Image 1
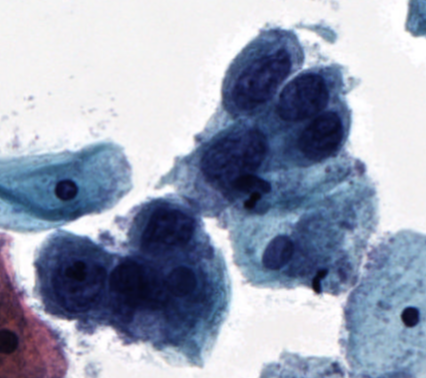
Papanicolaou-stained cervical cytology.
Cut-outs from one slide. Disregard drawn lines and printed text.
Atypical squamous cells, cannot exclude HSIL (ASC-H). Category: epithelial cell abnormality, squamous.
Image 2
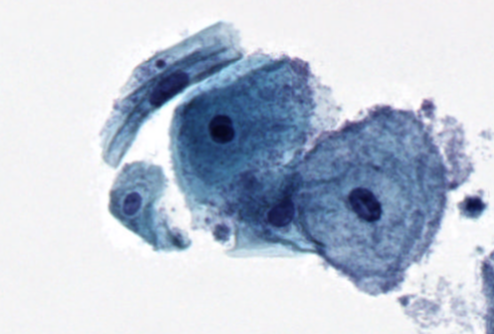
Read as intermediate squamous cell(s).
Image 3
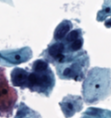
Atypical squamous cells, cannot exclude HSIL (ASC-H).
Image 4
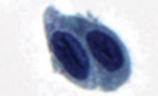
The finding here is atypical squamous cells, cannot exclude HSIL (ASC-H).
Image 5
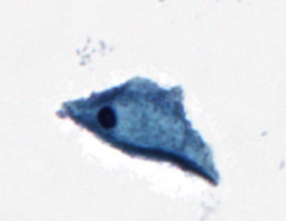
Read as superficial squamous cell(s).